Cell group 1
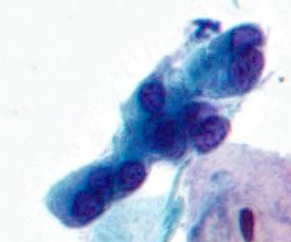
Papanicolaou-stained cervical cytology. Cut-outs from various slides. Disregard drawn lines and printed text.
Read as endocervical cell(s).
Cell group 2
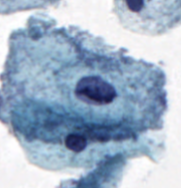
Intermediate squamous cell(s). Category: normal cellular component.